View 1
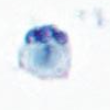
Gynecologic cytology (Pap test).
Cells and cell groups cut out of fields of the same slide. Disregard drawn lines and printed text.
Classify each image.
Seen here: Trichomonas vaginalis (category: organism).
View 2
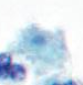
Read as Trichomonas vaginalis.
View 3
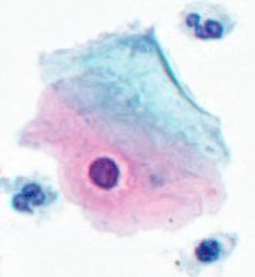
The finding here is intermediate squamous cell(s).
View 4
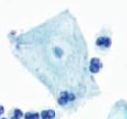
Superficial squamous cell(s). Category: normal cellular component.